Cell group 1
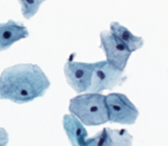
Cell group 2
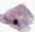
Cervical Pap test under the microscope.
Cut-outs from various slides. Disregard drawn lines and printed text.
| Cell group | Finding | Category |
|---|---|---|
| 1 | intermediate squamous cell(s) | normal cellular component |
| 2 | superficial squamous cell(s) | normal cellular component |